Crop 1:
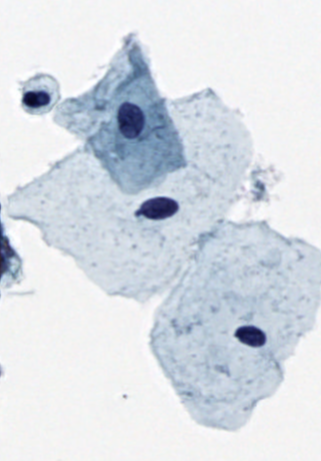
Cervical cytology, Papanicolaou stain.
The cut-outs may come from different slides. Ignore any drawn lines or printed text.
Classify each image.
Seen here: superficial squamous cell(s) (category: normal cellular component).
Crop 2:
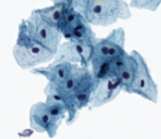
This shows ASC-US.
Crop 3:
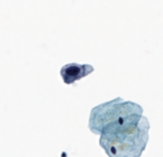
LSIL. Category: epithelial cell abnormality, squamous.